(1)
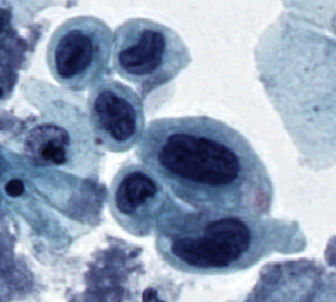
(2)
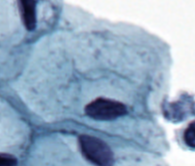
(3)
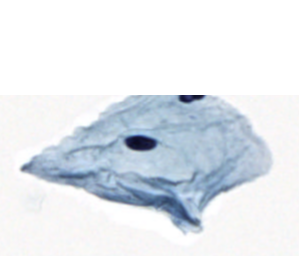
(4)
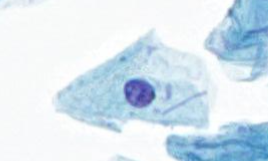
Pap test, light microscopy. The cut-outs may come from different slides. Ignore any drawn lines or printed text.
Image 1: HSIL
Image 2: superficial squamous cell(s)
Image 3: superficial squamous cell(s)
Image 4: LSIL